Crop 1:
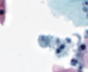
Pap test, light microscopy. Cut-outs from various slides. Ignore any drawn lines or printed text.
Trichomonas vaginalis. Category: organism.
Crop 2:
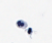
The finding here is polymorphonuclear neutrophil(s).
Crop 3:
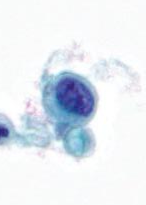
HSIL. Category: epithelial cell abnormality, squamous.
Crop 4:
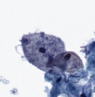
Interpretation: Gardnerella vaginalis.
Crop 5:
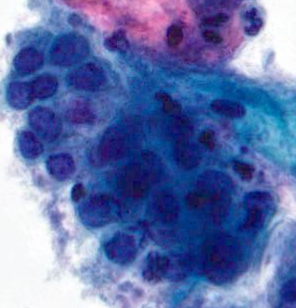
The finding here is endocervical glandular cell(s).
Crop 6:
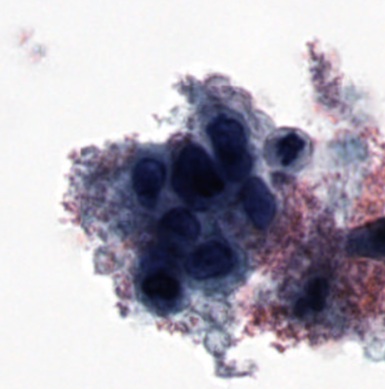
This shows squamous cell carcinoma (SCC).
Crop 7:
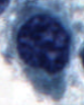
Seen here: ASC-H (category: epithelial cell abnormality, squamous).
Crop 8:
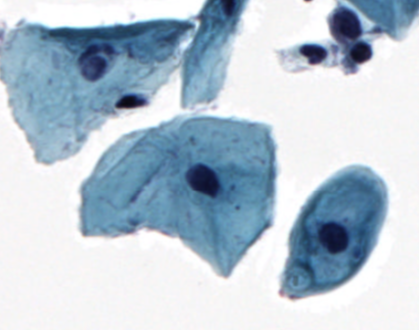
This shows intermediate squamous cell(s).